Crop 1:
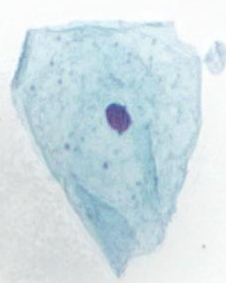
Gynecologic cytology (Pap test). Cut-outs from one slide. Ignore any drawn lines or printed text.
{"finding": "superficial squamous cell(s)", "category": "normal cellular component"}
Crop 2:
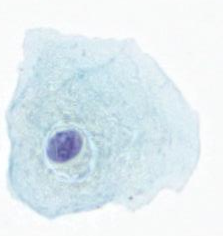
{"finding": "intermediate squamous cell(s)", "category": "normal cellular component"}
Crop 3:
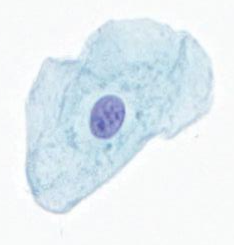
{"finding": "intermediate squamous cell(s)", "category": "normal cellular component"}
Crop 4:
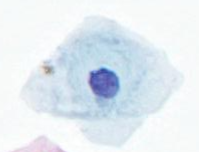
{"finding": "intermediate squamous cell(s)", "category": "normal cellular component"}
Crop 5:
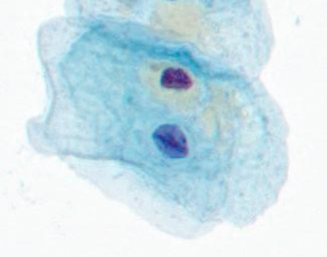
{"finding": "intermediate squamous cell(s)", "category": "normal cellular component"}